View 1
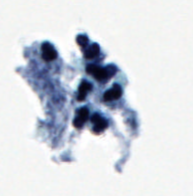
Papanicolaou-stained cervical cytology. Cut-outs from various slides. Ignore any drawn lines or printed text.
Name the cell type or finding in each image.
Polymorphonuclear neutrophil(s).
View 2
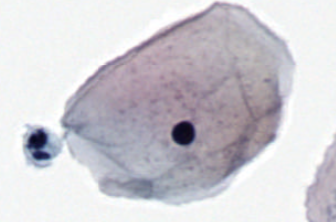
The finding here is superficial squamous cell(s).
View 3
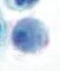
Trichomonas vaginalis. Category: organism.